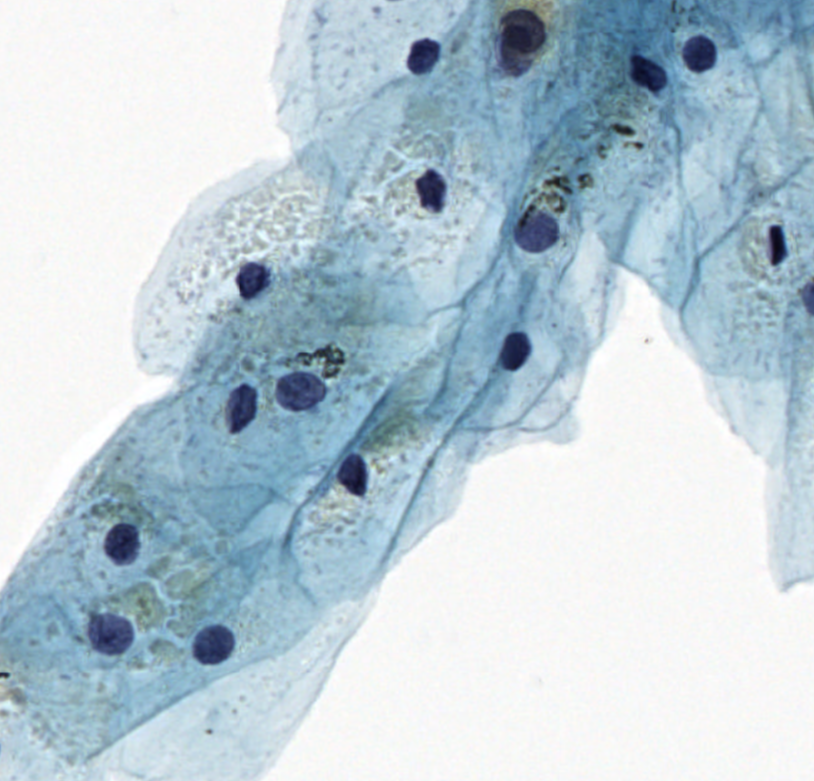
Cervical cytology, Papanicolaou stain.
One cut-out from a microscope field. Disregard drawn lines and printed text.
{"finding": "intermediate squamous cell(s)", "category": "normal cellular component"}